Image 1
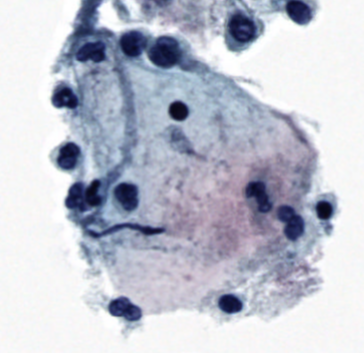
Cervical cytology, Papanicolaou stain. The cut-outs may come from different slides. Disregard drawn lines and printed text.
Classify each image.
Interpretation: intermediate squamous cell(s).
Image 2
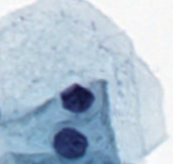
This shows intermediate squamous cell(s).
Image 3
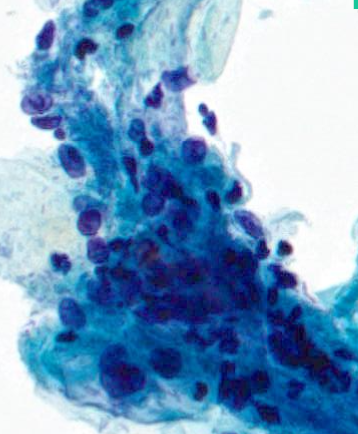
Interpretation: intermediate squamous cell(s).
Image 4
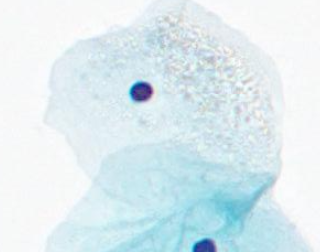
Seen here: superficial squamous cell(s) (category: normal cellular component).
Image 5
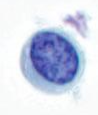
Seen here: high-grade squamous intraepithelial lesion (HSIL) (category: epithelial cell abnormality, squamous).
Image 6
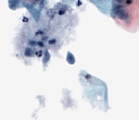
This shows Trichomonas vaginalis.
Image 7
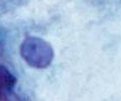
Read as intermediate squamous cell(s).
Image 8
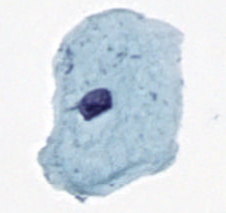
Seen here: intermediate squamous cell(s) (category: normal cellular component).